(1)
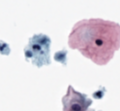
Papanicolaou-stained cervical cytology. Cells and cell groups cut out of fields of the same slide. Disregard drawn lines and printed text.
Read as Trichomonas vaginalis.
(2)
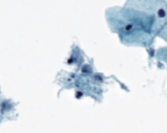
Interpretation: Trichomonas vaginalis.
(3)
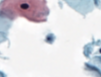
Seen here: Trichomonas vaginalis (category: organism).
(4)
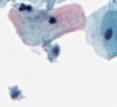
Seen here: Trichomonas vaginalis (category: organism).